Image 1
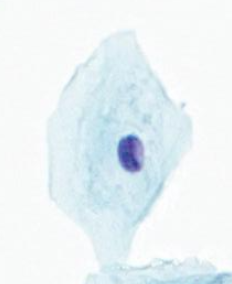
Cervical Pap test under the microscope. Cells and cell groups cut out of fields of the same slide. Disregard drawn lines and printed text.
This shows superficial squamous cell(s).
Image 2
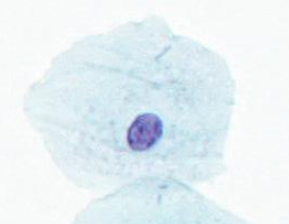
Seen here: superficial squamous cell(s) (category: normal cellular component).
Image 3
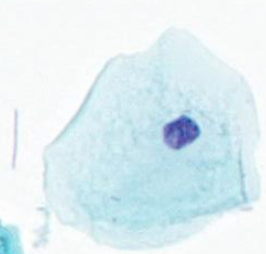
Superficial squamous cell(s).